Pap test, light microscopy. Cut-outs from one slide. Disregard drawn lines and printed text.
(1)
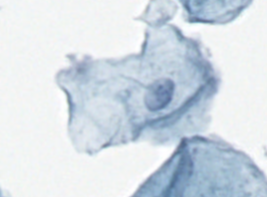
Finding: intermediate squamous cell(s)
Category: normal cellular component
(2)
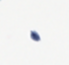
Finding: Trichomonas vaginalis
Category: organism
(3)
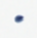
Finding: Trichomonas vaginalis
Category: organism